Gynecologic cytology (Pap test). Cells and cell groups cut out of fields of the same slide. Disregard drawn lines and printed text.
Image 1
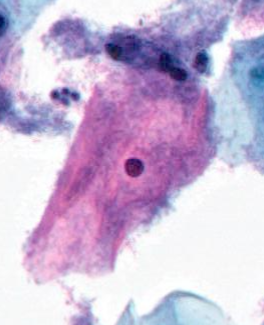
Finding: Gardnerella vaginalis
Category: organism
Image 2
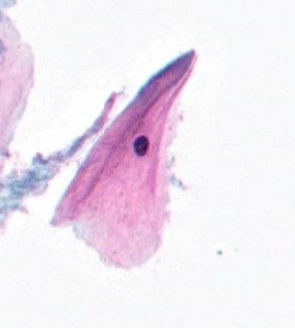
Finding: superficial squamous cell(s)
Category: normal cellular component
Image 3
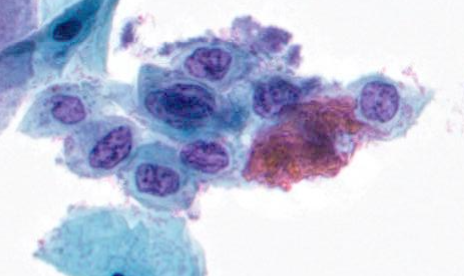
Finding: HSIL
Category: epithelial cell abnormality, squamous
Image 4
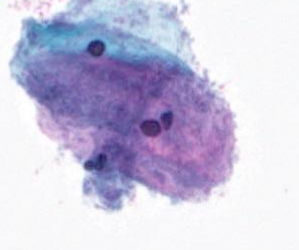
Finding: Gardnerella vaginalis
Category: organism
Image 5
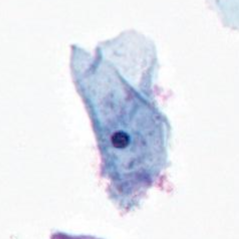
Finding: superficial squamous cell(s)
Category: normal cellular component
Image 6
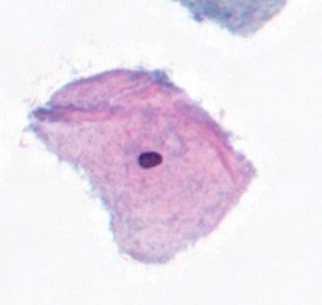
Finding: superficial squamous cell(s)
Category: normal cellular component
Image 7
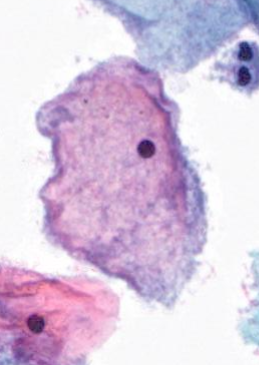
Finding: Gardnerella vaginalis
Category: organism
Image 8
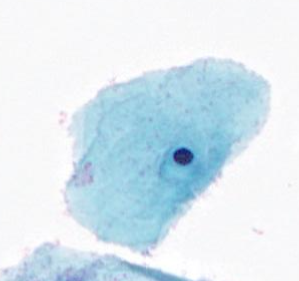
Finding: superficial squamous cell(s)
Category: normal cellular component